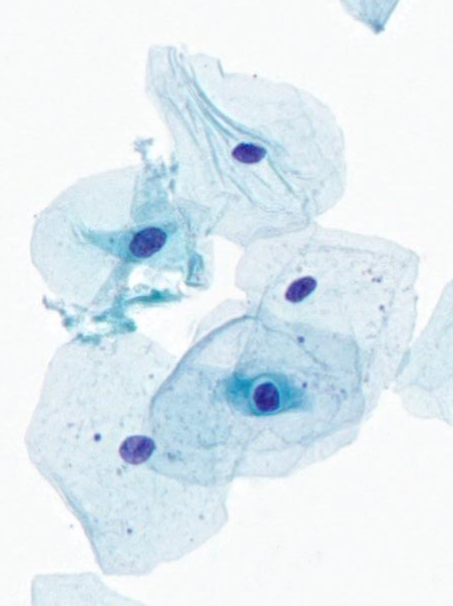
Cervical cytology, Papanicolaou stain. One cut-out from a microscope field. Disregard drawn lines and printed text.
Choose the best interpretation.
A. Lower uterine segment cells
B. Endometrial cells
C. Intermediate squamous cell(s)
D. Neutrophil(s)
C. Intermediate squamous cell(s)